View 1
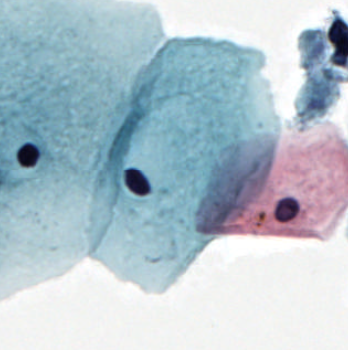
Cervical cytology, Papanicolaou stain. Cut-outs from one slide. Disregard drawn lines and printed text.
Read as superficial squamous cell(s).
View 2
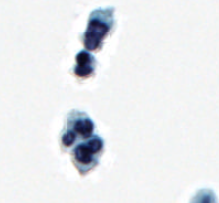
Polymorphonuclear neutrophil(s).
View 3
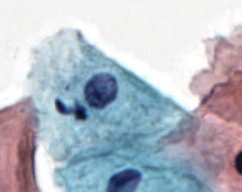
Interpretation: intermediate squamous cell(s).
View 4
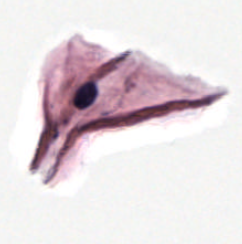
Superficial squamous cell(s).
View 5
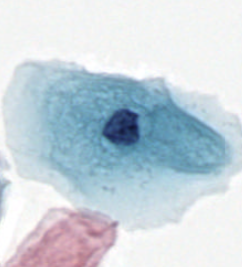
Seen here: intermediate squamous cell(s) (category: normal cellular component).
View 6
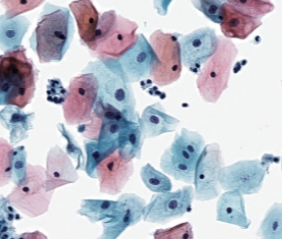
Intermediate squamous cell(s).
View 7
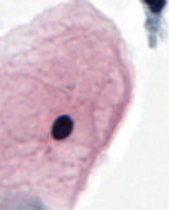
Read as superficial squamous cell(s).
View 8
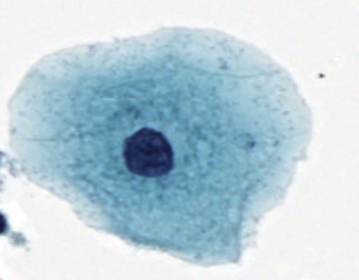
Intermediate squamous cell(s). Category: normal cellular component.